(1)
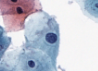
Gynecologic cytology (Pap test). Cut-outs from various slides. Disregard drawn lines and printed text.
Finding: ASC-US
Category: epithelial cell abnormality, squamous
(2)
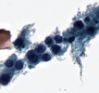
Finding: atypical glandular cells, NOS
Category: epithelial cell abnormality, glandular